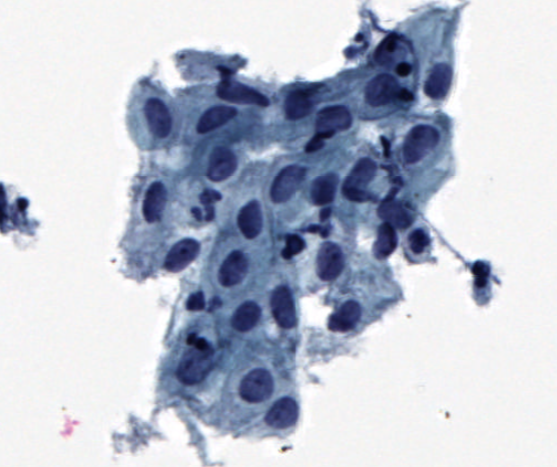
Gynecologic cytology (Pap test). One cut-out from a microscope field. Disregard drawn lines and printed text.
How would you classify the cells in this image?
Squamous metaplasia.